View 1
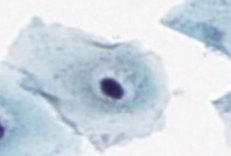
Papanicolaou-stained cervical cytology.
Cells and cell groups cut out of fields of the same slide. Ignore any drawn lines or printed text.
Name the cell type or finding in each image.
Squamous cell(s) with a perinuclear halo.
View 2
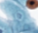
Squamous cell(s) with a perinuclear halo.
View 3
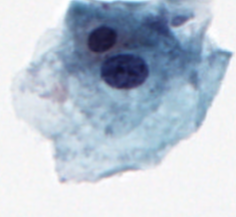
Intermediate squamous cell(s).